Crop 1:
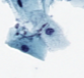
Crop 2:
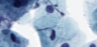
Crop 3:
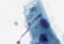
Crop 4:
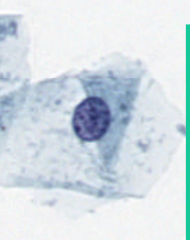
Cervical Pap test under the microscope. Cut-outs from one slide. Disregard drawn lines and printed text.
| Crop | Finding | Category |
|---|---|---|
| 1 | Candida spp. | organism |
| 2 | Candida spp. | organism |
| 3 | Candida spp. | organism |
| 4 | intermediate squamous cell(s) | normal cellular component |